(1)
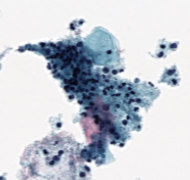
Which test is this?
Cervical cytology, Papanicolaou stain.
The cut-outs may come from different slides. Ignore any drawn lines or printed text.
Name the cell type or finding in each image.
Interpretation: neutrophil(s).
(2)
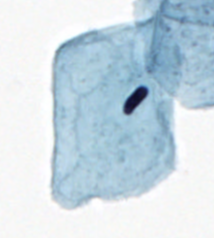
Superficial squamous cell(s).
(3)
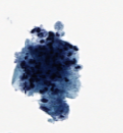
Read as neutrophil(s).
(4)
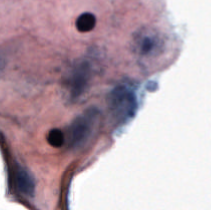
Interpretation: Trichomonas vaginalis.
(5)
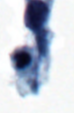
This shows neutrophil(s).